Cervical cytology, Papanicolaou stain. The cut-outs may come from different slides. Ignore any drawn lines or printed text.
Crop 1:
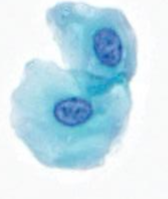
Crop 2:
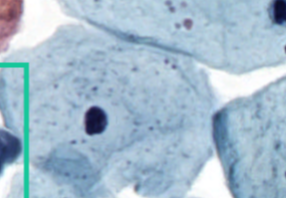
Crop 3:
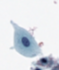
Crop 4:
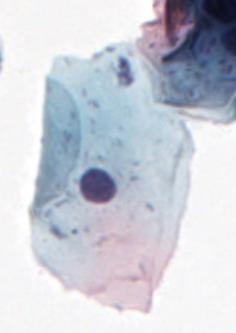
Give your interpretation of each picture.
Crop 1: squamous metaplasia
Crop 2: intermediate squamous cell(s)
Crop 3: squamous metaplasia
Crop 4: superficial squamous cell(s)